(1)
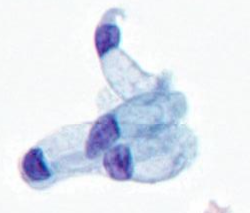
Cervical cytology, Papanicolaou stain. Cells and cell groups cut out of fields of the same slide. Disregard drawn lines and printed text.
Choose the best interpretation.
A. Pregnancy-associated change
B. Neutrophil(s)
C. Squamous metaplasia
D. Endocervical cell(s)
D. Endocervical cell(s)
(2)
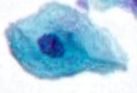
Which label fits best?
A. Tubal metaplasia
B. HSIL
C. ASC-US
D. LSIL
C. ASC-US